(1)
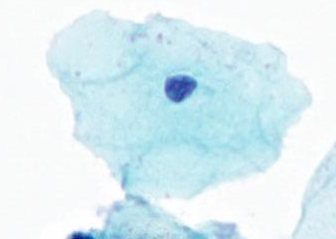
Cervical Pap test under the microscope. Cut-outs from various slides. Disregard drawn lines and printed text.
{"finding": "intermediate squamous cell(s)", "category": "normal cellular component"}
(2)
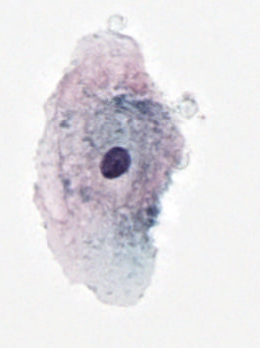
{"finding": "superficial squamous cell(s)", "category": "normal cellular component"}
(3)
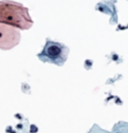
{"finding": "LSIL", "category": "epithelial cell abnormality, squamous"}
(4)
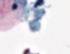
{"finding": "Trichomonas vaginalis", "category": "organism"}
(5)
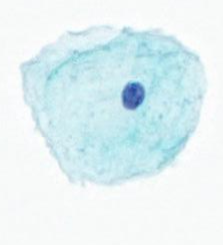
{"finding": "intermediate squamous cell(s)", "category": "normal cellular component"}
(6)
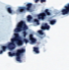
{"finding": "neutrophil(s)"}